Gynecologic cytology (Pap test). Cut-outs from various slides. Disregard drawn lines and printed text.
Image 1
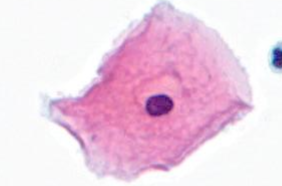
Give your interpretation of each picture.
Superficial squamous cell(s).
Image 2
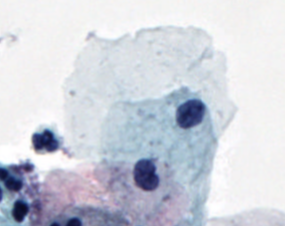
The finding here is intermediate squamous cell(s).